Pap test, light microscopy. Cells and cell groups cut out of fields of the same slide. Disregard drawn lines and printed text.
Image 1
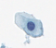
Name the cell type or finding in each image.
Parabasal cell(s).
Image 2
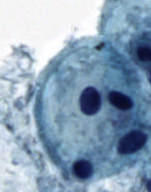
Intermediate squamous cell(s). Category: normal cellular component.
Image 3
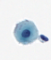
Parabasal cell(s).
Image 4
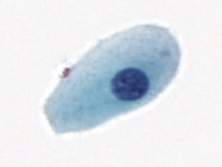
Read as intermediate squamous cell(s).
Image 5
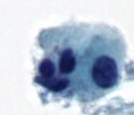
Seen here: parabasal cell(s) (category: normal cellular component).
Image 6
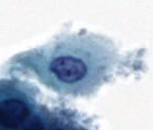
The finding here is parabasal cell(s).